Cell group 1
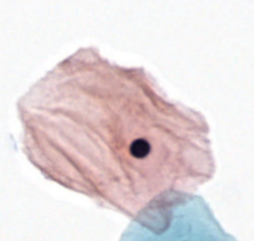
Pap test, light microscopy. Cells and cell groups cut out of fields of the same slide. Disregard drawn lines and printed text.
Finding: superficial squamous cell(s)
Category: normal cellular component
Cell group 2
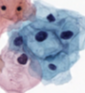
Finding: LSIL
Category: epithelial cell abnormality, squamous
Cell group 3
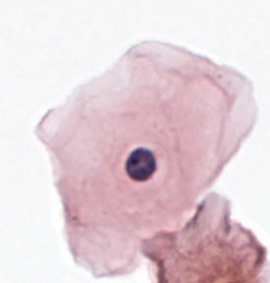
Finding: intermediate squamous cell(s)
Category: normal cellular component
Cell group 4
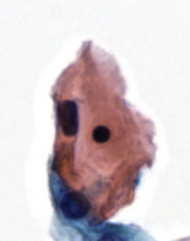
Finding: superficial squamous cell(s)
Category: normal cellular component
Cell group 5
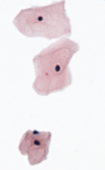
Finding: superficial squamous cell(s)
Category: normal cellular component